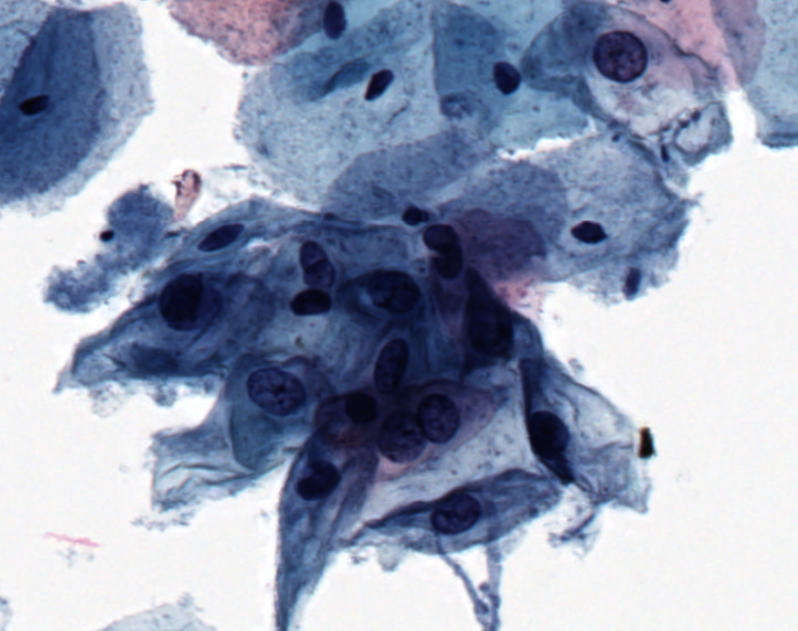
Cervical cytology, Papanicolaou stain.
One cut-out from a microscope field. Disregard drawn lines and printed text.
Finding: ASC-US
Category: epithelial cell abnormality, squamous